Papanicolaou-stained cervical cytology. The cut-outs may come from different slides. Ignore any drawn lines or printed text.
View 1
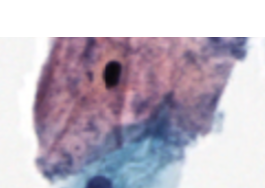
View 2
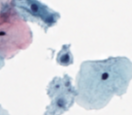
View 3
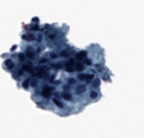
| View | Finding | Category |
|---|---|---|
| 1 | superficial squamous cell(s) | normal cellular component |
| 2 | Trichomonas vaginalis | organism |
| 3 | endocervical glandular cell(s) | normal cellular component |